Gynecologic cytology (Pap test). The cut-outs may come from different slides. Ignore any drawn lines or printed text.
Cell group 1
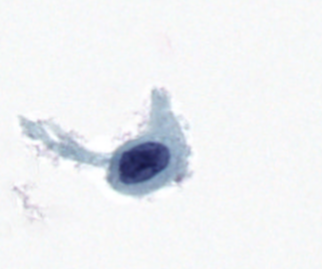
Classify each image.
HSIL.
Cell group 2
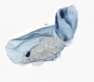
Superficial squamous cell(s).
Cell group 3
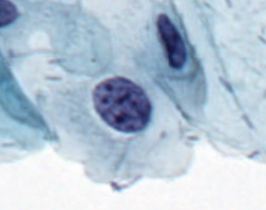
The finding here is low-grade squamous intraepithelial lesion (LSIL).